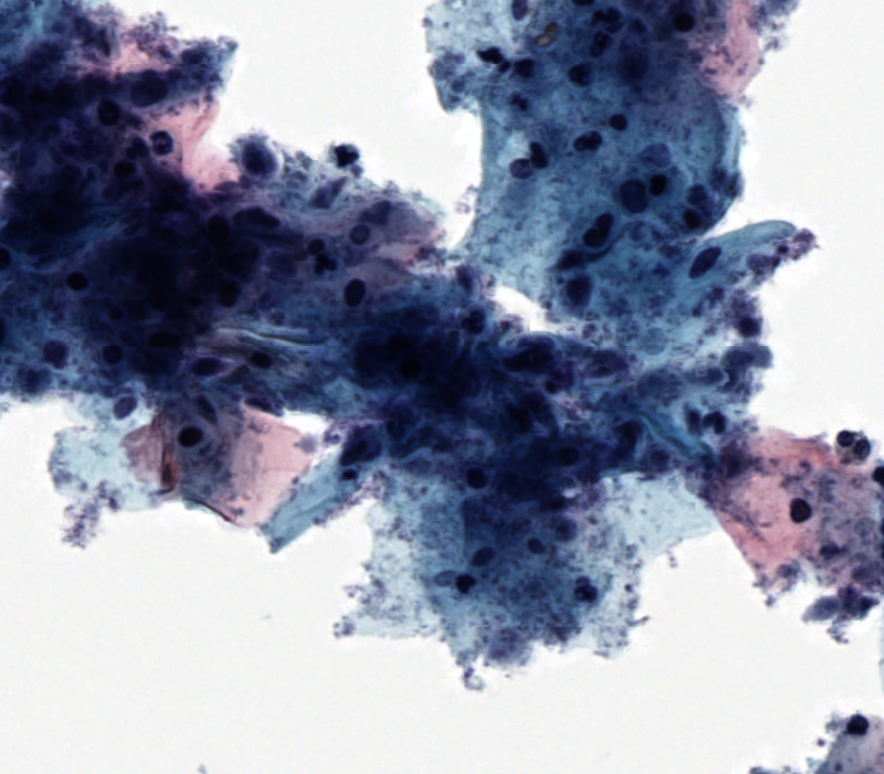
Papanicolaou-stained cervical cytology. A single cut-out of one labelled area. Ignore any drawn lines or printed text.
Seen here: Gardnerella vaginalis (shift in flora suggestive of bacterial vaginosis) (category: organism).